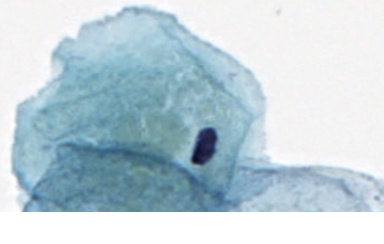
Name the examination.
Cervical cytology, Papanicolaou stain.
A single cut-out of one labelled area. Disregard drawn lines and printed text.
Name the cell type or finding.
Seen here: superficial squamous cell(s) (category: normal cellular component).